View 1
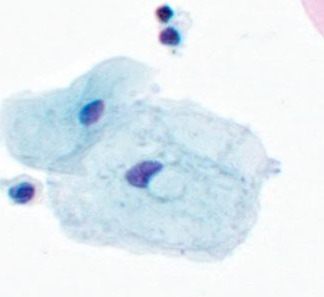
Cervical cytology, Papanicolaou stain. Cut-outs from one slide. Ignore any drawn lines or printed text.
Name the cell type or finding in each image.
Intermediate squamous cell(s). Category: normal cellular component.
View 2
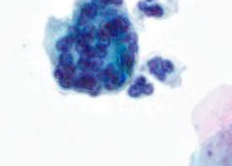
The finding here is polymorphonuclear neutrophil(s).
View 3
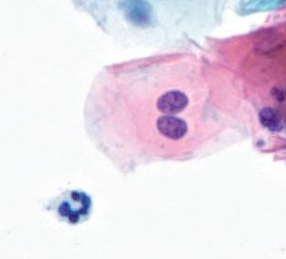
This shows atypical squamous cells of undetermined significance (ASC-US).
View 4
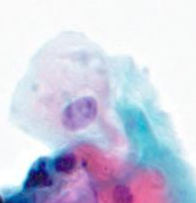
Read as keratotic change.
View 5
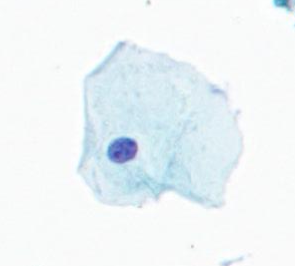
Seen here: intermediate squamous cell(s) (category: normal cellular component).